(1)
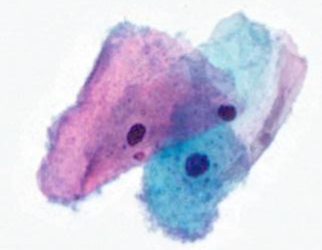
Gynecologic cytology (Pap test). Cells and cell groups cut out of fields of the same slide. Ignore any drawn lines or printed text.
Interpretation: superficial squamous cell(s).
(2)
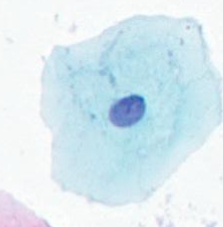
This shows intermediate squamous cell(s).